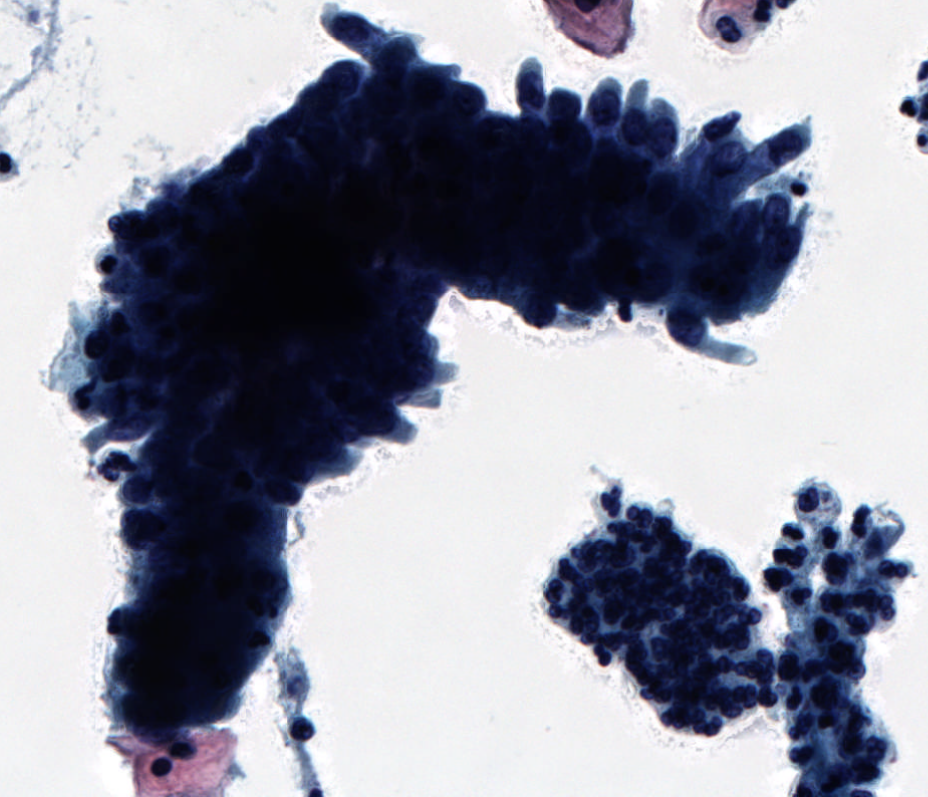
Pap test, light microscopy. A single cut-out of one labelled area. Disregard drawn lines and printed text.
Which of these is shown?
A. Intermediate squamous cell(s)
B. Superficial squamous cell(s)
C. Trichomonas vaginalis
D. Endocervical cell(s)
D. Endocervical cell(s)